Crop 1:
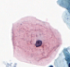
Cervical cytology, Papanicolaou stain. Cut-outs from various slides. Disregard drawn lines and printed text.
{"finding": "superficial squamous cell(s)", "category": "normal cellular component"}
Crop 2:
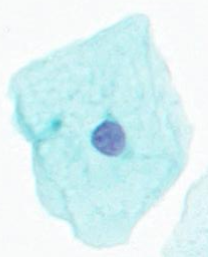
{"finding": "intermediate squamous cell(s)", "category": "normal cellular component"}
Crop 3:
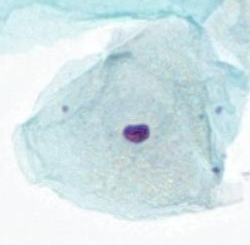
{"finding": "superficial squamous cell(s)", "category": "normal cellular component"}